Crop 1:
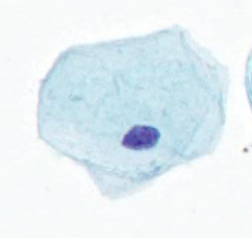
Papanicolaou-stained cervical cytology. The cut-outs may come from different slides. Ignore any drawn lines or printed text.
Finding: intermediate squamous cell(s)
Category: normal cellular component
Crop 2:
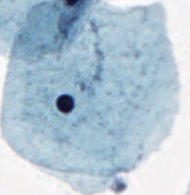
Finding: superficial squamous cell(s)
Category: normal cellular component